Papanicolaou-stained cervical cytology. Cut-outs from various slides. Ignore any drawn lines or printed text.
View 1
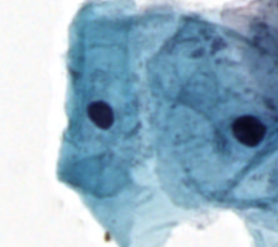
Seen here: superficial squamous cell(s) (category: normal cellular component).
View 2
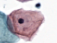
Superficial squamous cell(s).
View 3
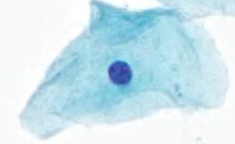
Intermediate squamous cell(s). Category: normal cellular component.
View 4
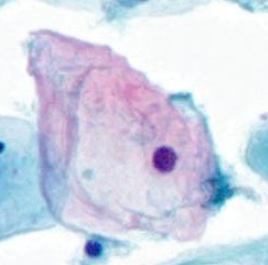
This shows superficial squamous cell(s).
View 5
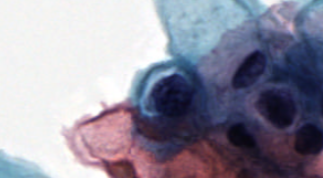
Low-grade squamous intraepithelial lesion (LSIL).
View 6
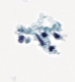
The finding here is neutrophil(s).
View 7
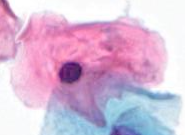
This shows superficial squamous cell(s).
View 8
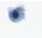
This shows squamous metaplasia.